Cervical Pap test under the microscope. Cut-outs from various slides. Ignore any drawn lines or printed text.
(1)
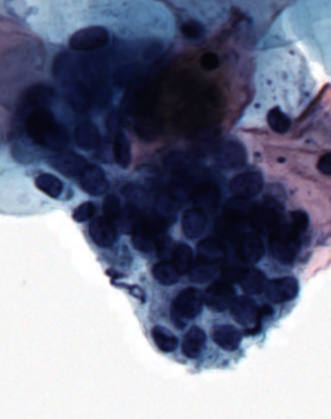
The finding here is endocervical glandular cell(s).
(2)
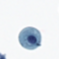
Squamous metaplasia. Category: non-neoplastic finding.